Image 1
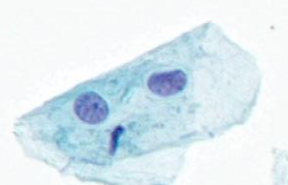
Pap test, light microscopy.
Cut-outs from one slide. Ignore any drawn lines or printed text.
The finding here is intermediate squamous cell(s).
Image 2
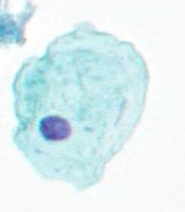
Intermediate squamous cell(s). Category: normal cellular component.